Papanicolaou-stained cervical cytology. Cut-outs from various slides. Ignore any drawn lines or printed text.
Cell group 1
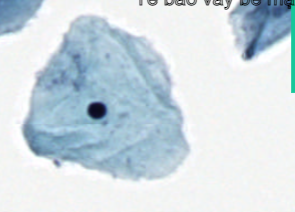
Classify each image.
Read as superficial squamous cell(s).
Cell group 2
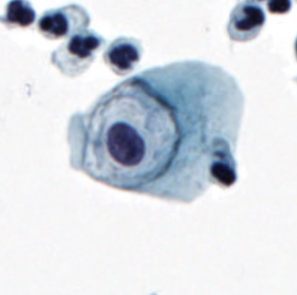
Read as low-grade squamous intraepithelial lesion (LSIL).
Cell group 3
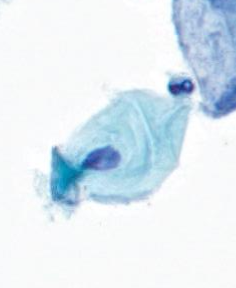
Intermediate squamous cell(s).
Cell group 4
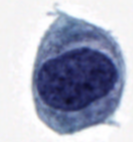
Read as atypical squamous cells, cannot exclude HSIL (ASC-H).
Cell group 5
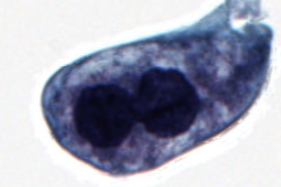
Read as low-grade squamous intraepithelial lesion (LSIL).
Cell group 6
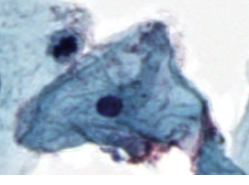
Interpretation: intermediate squamous cell(s).
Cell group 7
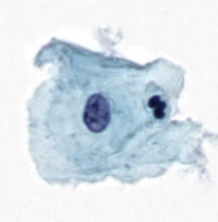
Read as intermediate squamous cell(s).
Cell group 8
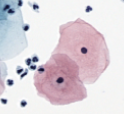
Read as superficial squamous cell(s).